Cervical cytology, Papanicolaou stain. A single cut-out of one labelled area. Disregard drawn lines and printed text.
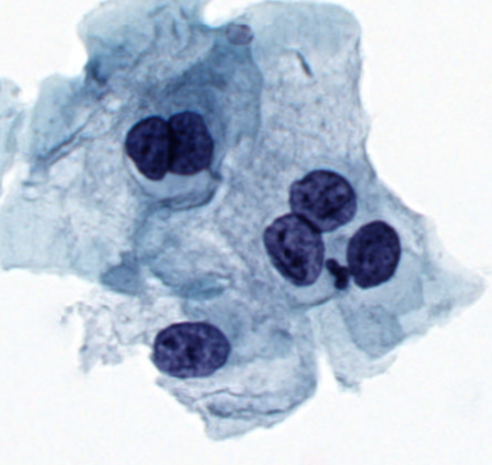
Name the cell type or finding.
LSIL.